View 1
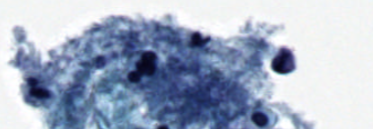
Gynecologic cytology (Pap test).
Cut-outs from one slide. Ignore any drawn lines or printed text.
This shows polymorphonuclear neutrophil(s).
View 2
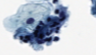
Polymorphonuclear neutrophil(s).
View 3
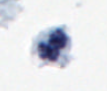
Interpretation: polymorphonuclear neutrophil(s).
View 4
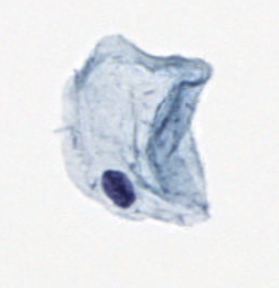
The finding here is intermediate squamous cell(s).
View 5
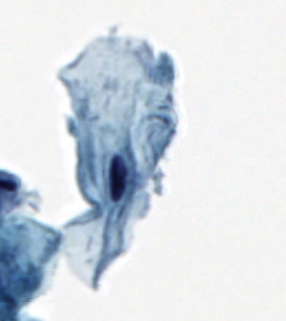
The finding here is superficial squamous cell(s).